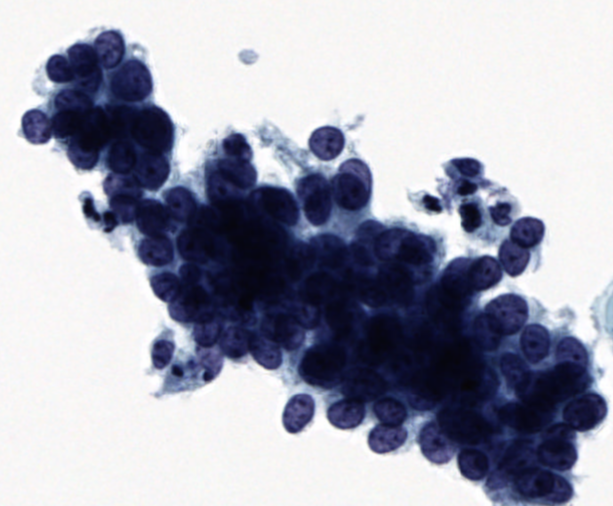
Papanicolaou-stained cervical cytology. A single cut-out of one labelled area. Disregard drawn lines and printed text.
This shows HSIL.